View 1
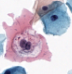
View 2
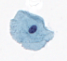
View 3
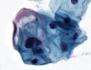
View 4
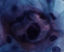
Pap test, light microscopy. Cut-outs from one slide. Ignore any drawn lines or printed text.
{"view_1": "LSIL", "view_2": "intermediate squamous cell(s)", "view_3": "LSIL", "view_4": "LSIL"}